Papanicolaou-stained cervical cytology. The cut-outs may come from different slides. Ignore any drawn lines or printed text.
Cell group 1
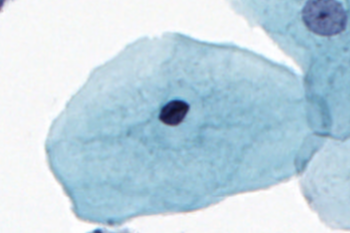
Read as superficial squamous cell(s).
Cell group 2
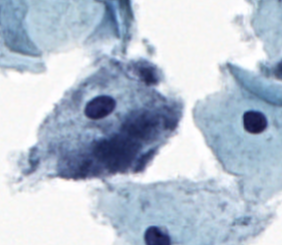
Shift in flora suggestive of bacterial vaginosis.
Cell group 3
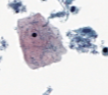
The finding here is superficial squamous cell(s).